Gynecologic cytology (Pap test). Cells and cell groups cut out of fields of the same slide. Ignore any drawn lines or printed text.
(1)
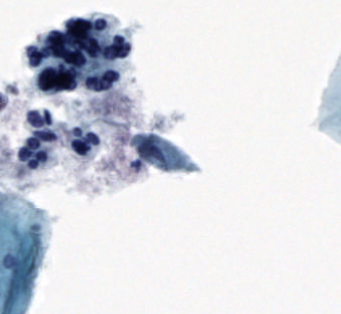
{"finding": "Trichomonas vaginalis", "category": "organism"}
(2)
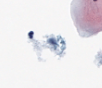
{"finding": "Trichomonas vaginalis", "category": "organism"}
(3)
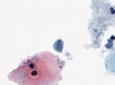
{"finding": "Trichomonas vaginalis", "category": "organism"}